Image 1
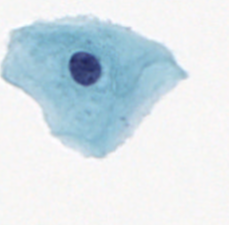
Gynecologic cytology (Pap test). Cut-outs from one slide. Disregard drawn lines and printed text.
Finding: intermediate squamous cell(s)
Category: normal cellular component
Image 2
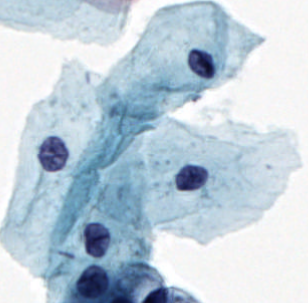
Finding: intermediate squamous cell(s)
Category: normal cellular component
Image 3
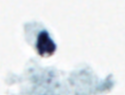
Finding: polymorphonuclear neutrophil(s)
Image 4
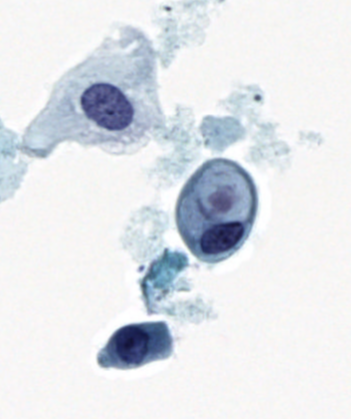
Finding: squamous metaplasia
Category: non-neoplastic finding